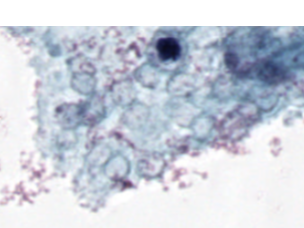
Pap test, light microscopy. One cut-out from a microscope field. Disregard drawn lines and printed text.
Finding: superficial squamous cell(s)
Category: normal cellular component